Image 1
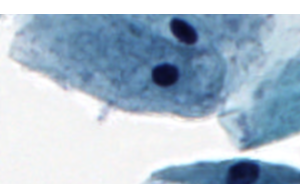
Cervical Pap test under the microscope.
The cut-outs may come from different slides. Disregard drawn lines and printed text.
Finding: intermediate squamous cell(s)
Category: normal cellular component
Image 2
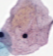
Finding: superficial squamous cell(s)
Category: normal cellular component
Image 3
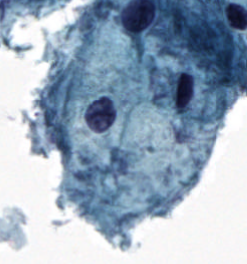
Finding: superficial squamous cell(s)
Category: normal cellular component
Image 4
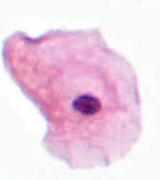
Finding: superficial squamous cell(s)
Category: normal cellular component
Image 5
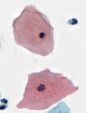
Finding: superficial squamous cell(s)
Category: normal cellular component
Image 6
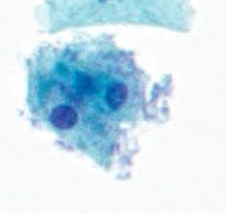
Finding: shift in flora suggestive of bacterial vaginosis
Category: organism
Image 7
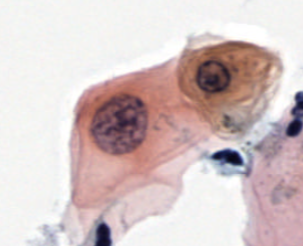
Finding: low-grade squamous intraepithelial lesion (LSIL)
Category: epithelial cell abnormality, squamous
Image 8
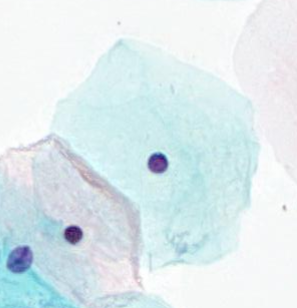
Finding: superficial squamous cell(s)
Category: normal cellular component